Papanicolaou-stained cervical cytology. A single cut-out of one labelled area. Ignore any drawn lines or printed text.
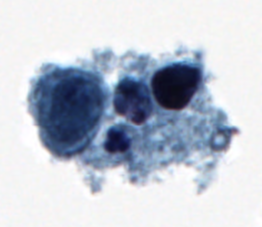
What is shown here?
The finding here is HSIL.